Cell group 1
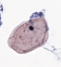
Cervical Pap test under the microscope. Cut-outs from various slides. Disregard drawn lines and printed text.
The finding here is superficial squamous cell(s).
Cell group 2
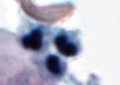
This shows neutrophil(s).